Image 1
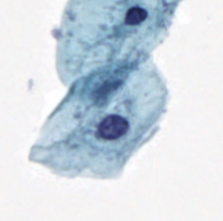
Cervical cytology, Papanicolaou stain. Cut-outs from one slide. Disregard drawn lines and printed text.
Read as intermediate squamous cell(s).
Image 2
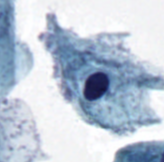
Seen here: intermediate squamous cell(s) (category: normal cellular component).